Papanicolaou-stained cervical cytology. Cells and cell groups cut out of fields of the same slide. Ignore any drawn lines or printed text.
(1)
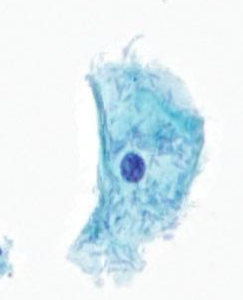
Finding: intermediate squamous cell(s)
Category: normal cellular component
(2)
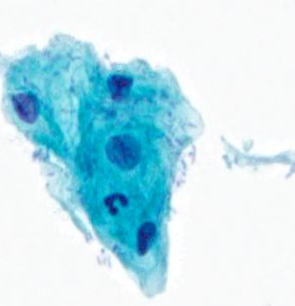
Finding: squamous metaplasia
Category: non-neoplastic finding
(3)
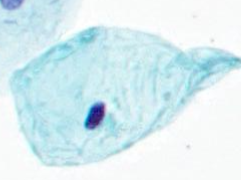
Finding: superficial squamous cell(s)
Category: normal cellular component
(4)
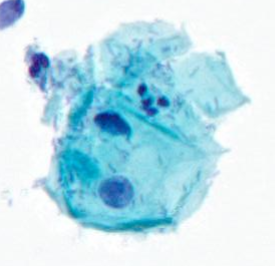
Finding: intermediate squamous cell(s)
Category: normal cellular component
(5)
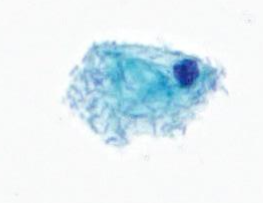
Finding: superficial squamous cell(s)
Category: normal cellular component